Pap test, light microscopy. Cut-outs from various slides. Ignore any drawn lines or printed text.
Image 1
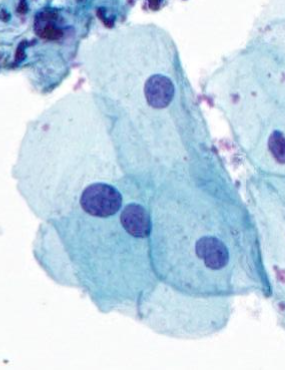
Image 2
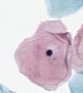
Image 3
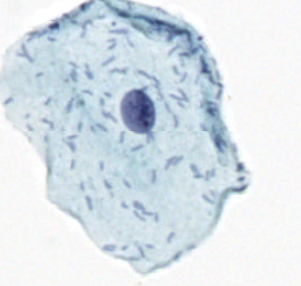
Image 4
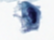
Image 1: intermediate squamous cell(s)
Image 2: superficial squamous cell(s)
Image 3: intermediate squamous cell(s)
Image 4: atypical squamous cells, cannot exclude HSIL (ASC-H)